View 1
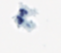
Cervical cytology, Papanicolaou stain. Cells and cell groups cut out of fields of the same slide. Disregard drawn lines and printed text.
{"finding": "Trichomonas vaginalis", "category": "organism"}
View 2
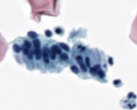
{"finding": "endocervical cell(s)", "category": "normal cellular component"}
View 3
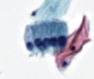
{"finding": "endocervical cell(s)", "category": "normal cellular component"}
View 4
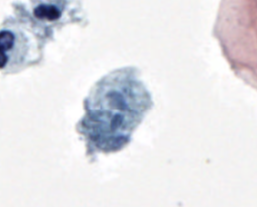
{"finding": "Trichomonas vaginalis", "category": "organism"}
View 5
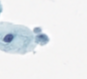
{"finding": "Trichomonas vaginalis", "category": "organism"}
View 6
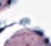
{"finding": "Trichomonas vaginalis", "category": "organism"}
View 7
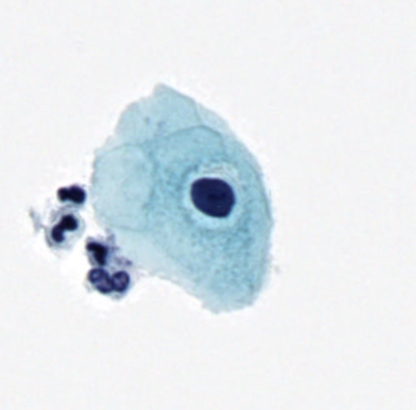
{"finding": "intermediate squamous cell(s)", "category": "normal cellular component"}
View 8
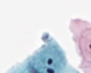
{"finding": "Trichomonas vaginalis", "category": "organism"}